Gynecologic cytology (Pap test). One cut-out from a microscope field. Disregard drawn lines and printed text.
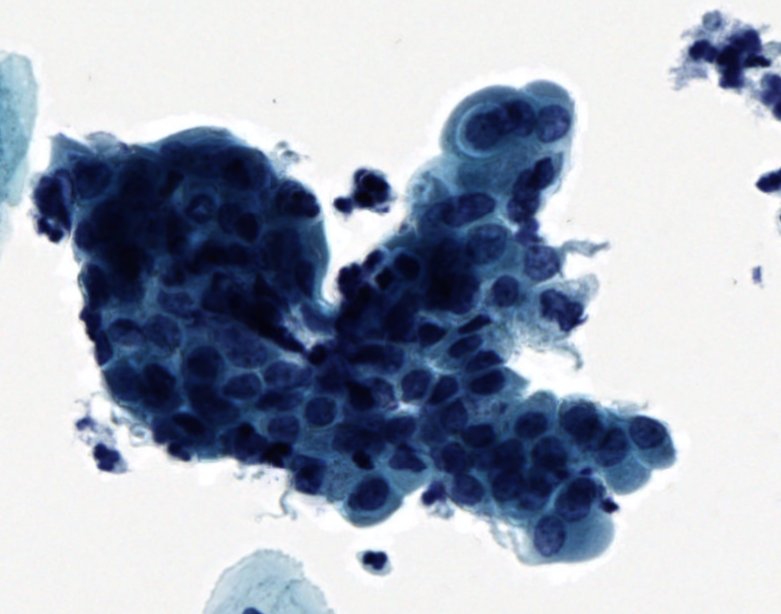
Finding: squamous metaplasia
Category: non-neoplastic finding